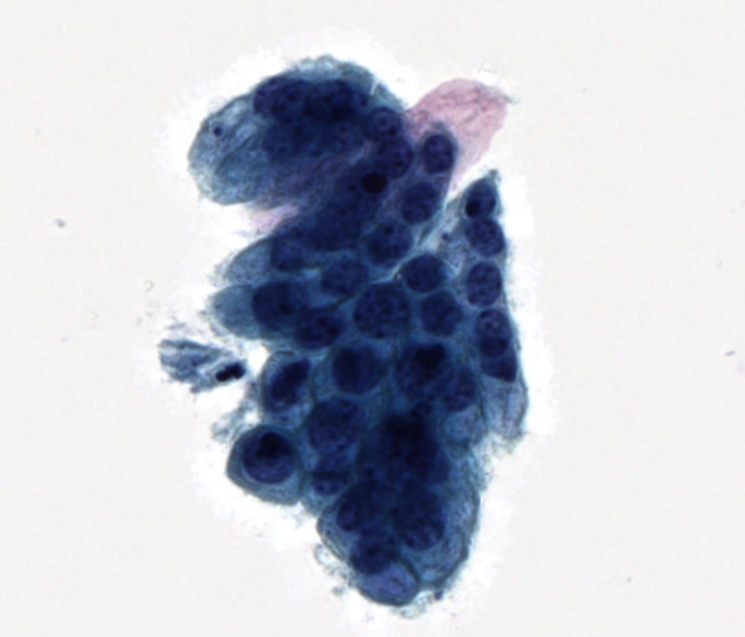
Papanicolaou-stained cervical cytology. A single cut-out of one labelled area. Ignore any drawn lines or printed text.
Seen here: endocervical glandular cell(s) (category: normal cellular component).